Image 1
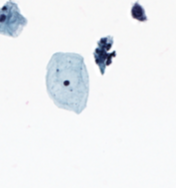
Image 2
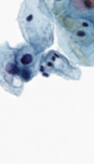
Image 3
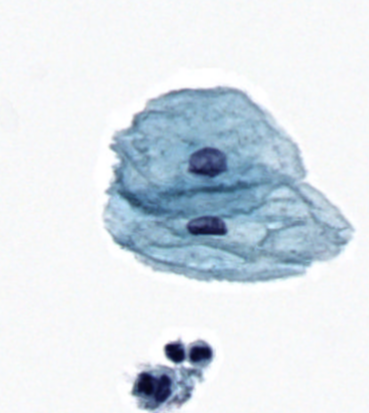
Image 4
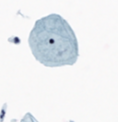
Pap test, light microscopy.
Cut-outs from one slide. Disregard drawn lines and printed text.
{"image_1": "superficial squamous cell(s)", "image_2": "LSIL", "image_3": "intermediate squamous cell(s)", "image_4": "superficial squamous cell(s)"}